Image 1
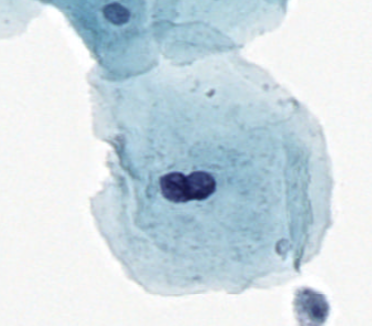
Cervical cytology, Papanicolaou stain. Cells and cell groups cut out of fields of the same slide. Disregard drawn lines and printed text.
Read as Trichomonas vaginalis.
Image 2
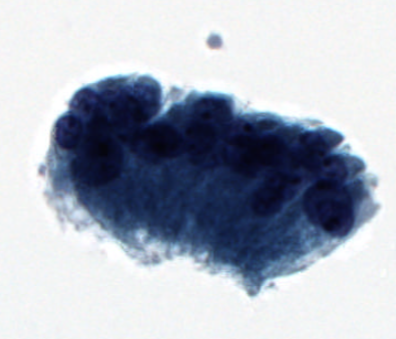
Read as endocervical cell(s).
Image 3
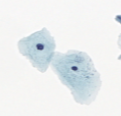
Read as superficial squamous cell(s).